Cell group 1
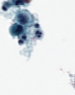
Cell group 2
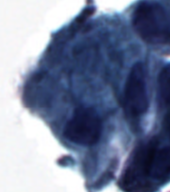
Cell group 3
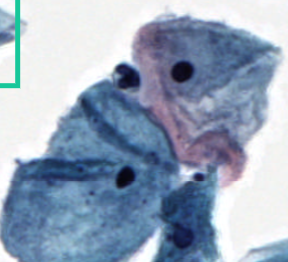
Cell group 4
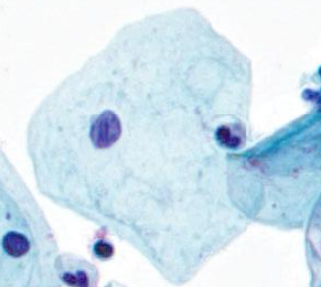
Papanicolaou-stained cervical cytology.
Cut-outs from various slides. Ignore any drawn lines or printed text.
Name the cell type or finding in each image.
Cell group 1: neutrophil(s)
Cell group 2: endocervical cell(s)
Cell group 3: superficial squamous cell(s)
Cell group 4: intermediate squamous cell(s)